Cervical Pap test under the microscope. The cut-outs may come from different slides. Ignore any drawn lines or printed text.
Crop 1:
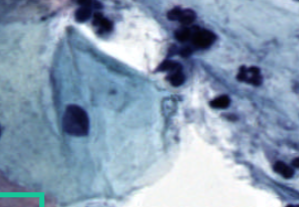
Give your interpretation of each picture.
Intermediate squamous cell(s). Category: normal cellular component.
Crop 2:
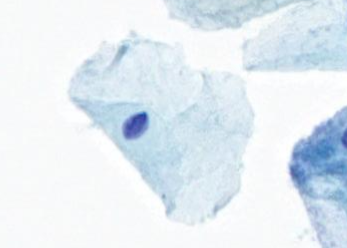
This shows intermediate squamous cell(s).
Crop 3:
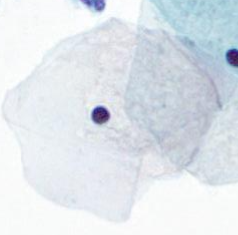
The finding here is superficial squamous cell(s).
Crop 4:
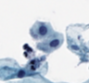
The finding here is parabasal cell(s).
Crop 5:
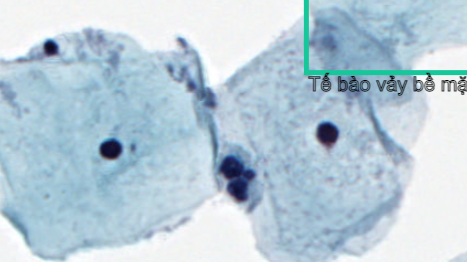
Superficial squamous cell(s). Category: normal cellular component.